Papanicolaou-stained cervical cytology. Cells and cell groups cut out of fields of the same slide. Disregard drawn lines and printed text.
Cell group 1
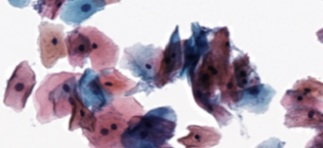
Interpretation: Candida spp.
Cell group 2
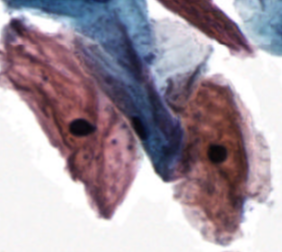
The finding here is superficial squamous cell(s).
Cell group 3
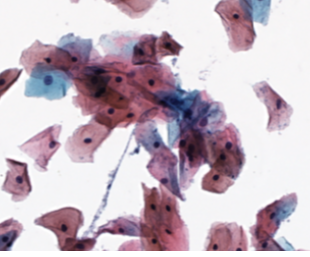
Interpretation: Candida spp.
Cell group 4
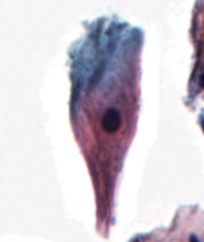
Interpretation: superficial squamous cell(s).
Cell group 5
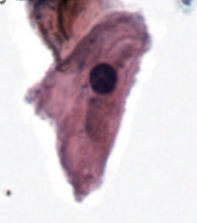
Superficial squamous cell(s). Category: normal cellular component.
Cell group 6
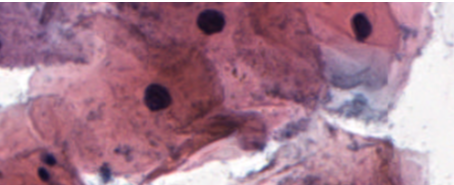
Seen here: superficial squamous cell(s) (category: normal cellular component).
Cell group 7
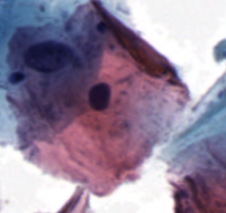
Superficial squamous cell(s).
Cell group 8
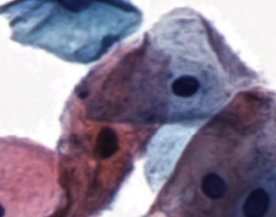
Superficial squamous cell(s).